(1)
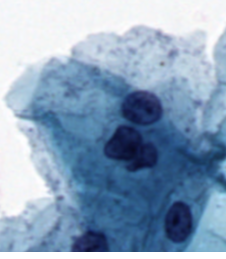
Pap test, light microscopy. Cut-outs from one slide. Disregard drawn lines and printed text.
Interpretation: intermediate squamous cell(s).
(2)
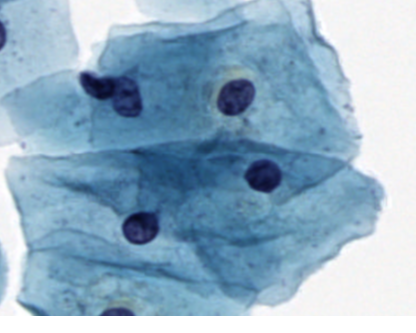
Read as intermediate squamous cell(s).
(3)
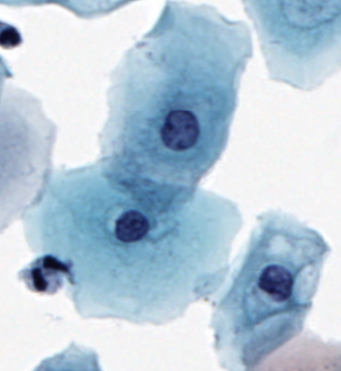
The finding here is intermediate squamous cell(s).
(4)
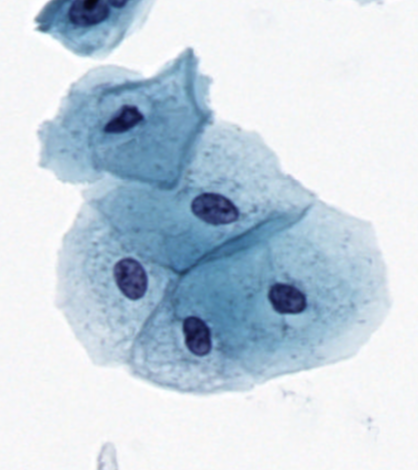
Read as intermediate squamous cell(s).
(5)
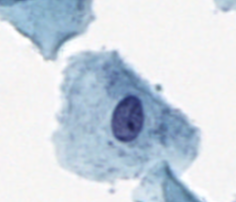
Interpretation: intermediate squamous cell(s).
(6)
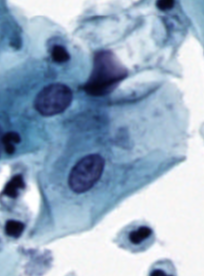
Intermediate squamous cell(s). Category: normal cellular component.